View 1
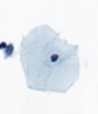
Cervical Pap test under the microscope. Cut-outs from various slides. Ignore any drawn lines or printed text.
{"finding": "superficial squamous cell(s)", "category": "normal cellular component"}
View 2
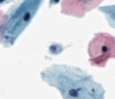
{"finding": "Trichomonas vaginalis", "category": "organism"}
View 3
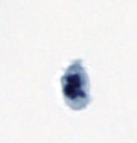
{"finding": "neutrophil(s)"}
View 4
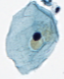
{"finding": "intermediate squamous cell(s)", "category": "normal cellular component"}
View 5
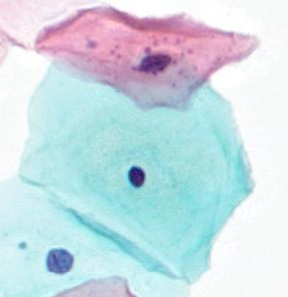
{"finding": "superficial squamous cell(s)", "category": "normal cellular component"}